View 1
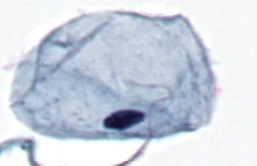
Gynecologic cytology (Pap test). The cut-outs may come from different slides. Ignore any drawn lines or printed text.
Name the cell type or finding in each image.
Read as superficial squamous cell(s).
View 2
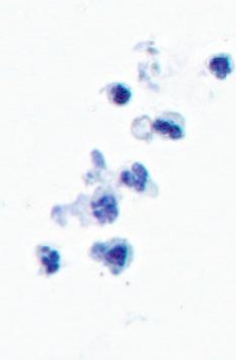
Neutrophil(s).
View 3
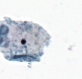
Read as Gardnerella vaginalis.
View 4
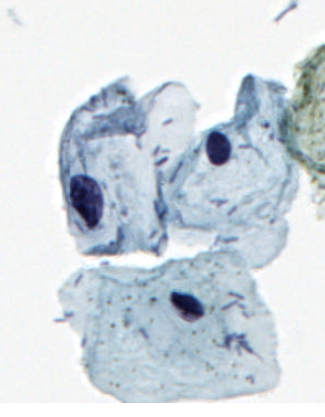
This shows intermediate squamous cell(s).
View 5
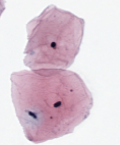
Read as superficial squamous cell(s).
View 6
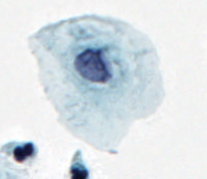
Read as intermediate squamous cell(s).